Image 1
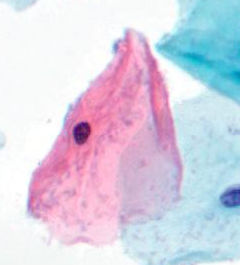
Cervical cytology, Papanicolaou stain.
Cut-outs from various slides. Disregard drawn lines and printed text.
{"finding": "superficial squamous cell(s)", "category": "normal cellular component"}
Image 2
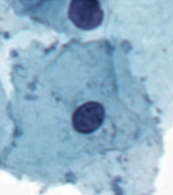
{"finding": "intermediate squamous cell(s)", "category": "normal cellular component"}
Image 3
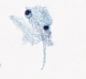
{"finding": "neutrophil(s)"}
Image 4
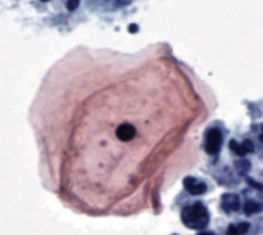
{"finding": "superficial squamous cell(s)", "category": "normal cellular component"}
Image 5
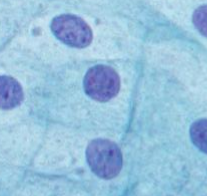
{"finding": "intermediate squamous cell(s)", "category": "normal cellular component"}
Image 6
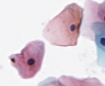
{"finding": "superficial squamous cell(s)", "category": "normal cellular component"}
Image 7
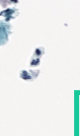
{"finding": "neutrophil(s)"}
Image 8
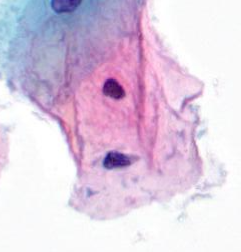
{"finding": "superficial squamous cell(s)", "category": "normal cellular component"}